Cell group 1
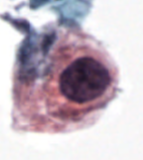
Cervical Pap test under the microscope.
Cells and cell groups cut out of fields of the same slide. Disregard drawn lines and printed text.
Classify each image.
The finding here is ASC-US.
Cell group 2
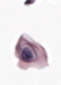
Interpretation: ASC-US.
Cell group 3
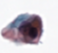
ASC-US.
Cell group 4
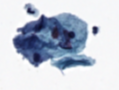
Seen here: Gardnerella vaginalis (category: organism).
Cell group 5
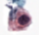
The finding here is ASC-US.
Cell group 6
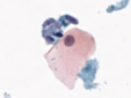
Read as keratotic change.
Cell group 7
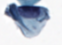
The finding here is ASC-US.
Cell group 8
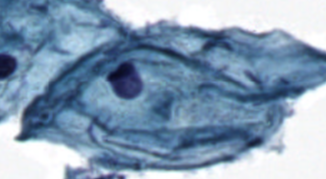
The finding here is superficial squamous cell(s).